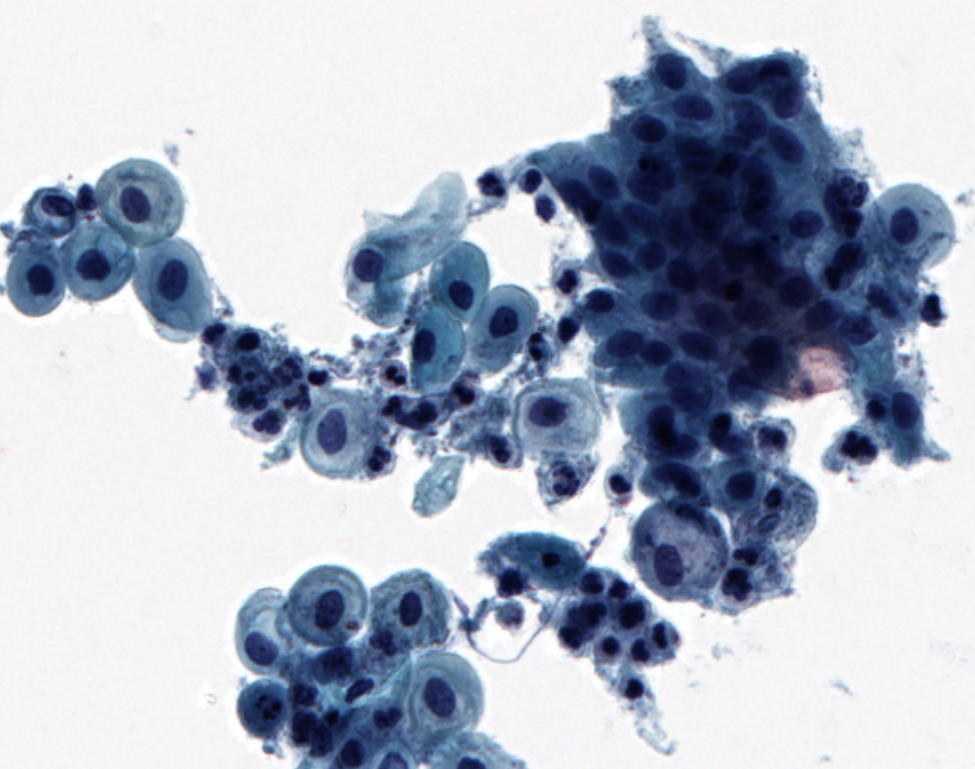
Gynecologic cytology (Pap test).
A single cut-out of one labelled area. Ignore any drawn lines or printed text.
Finding: squamous metaplasia
Category: non-neoplastic finding